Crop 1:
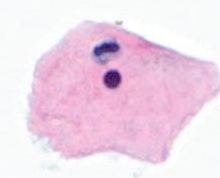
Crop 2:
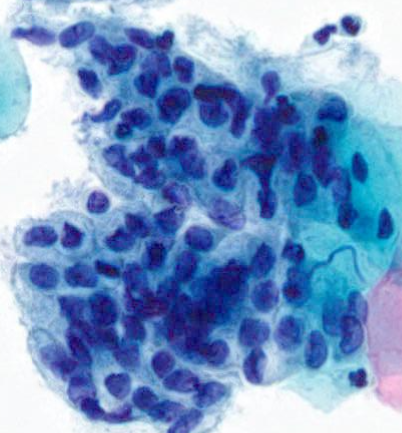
Gynecologic cytology (Pap test).
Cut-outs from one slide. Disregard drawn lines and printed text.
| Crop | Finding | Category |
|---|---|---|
| 1 | superficial squamous cell(s) | normal cellular component |
| 2 | endocervical cell(s) | normal cellular component |